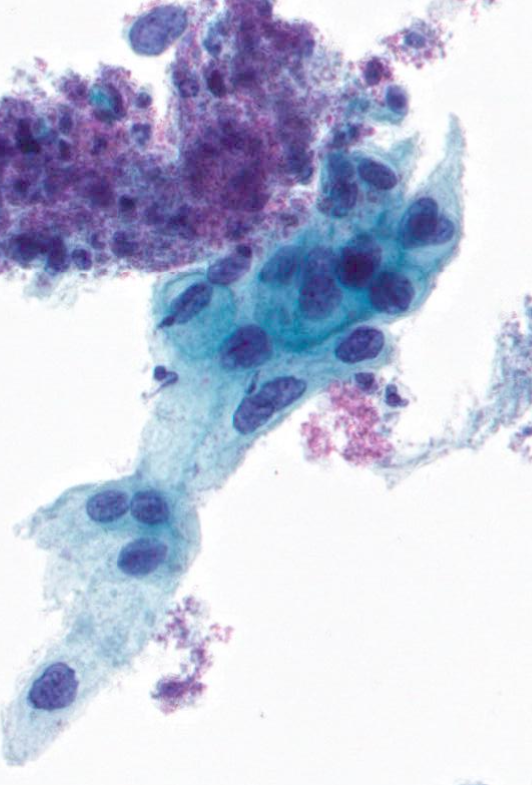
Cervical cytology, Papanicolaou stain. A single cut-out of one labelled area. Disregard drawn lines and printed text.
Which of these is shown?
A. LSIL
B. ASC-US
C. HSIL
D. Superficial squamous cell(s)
C. HSIL